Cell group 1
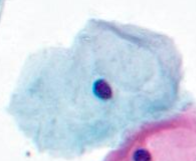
Gynecologic cytology (Pap test).
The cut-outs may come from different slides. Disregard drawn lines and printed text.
The finding here is superficial squamous cell(s).
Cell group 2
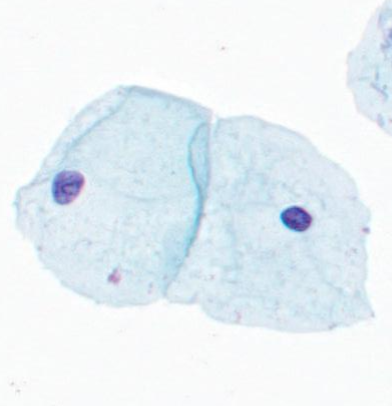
Read as intermediate squamous cell(s).
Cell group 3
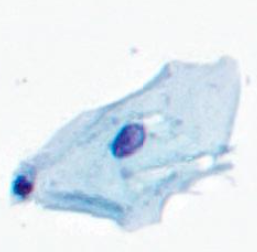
Intermediate squamous cell(s). Category: normal cellular component.
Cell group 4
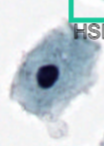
The finding here is intermediate squamous cell(s).
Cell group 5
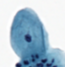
Squamous metaplasia.
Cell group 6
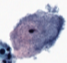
Read as shift in flora suggestive of bacterial vaginosis.
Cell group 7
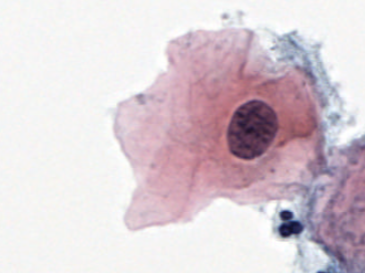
The finding here is squamous cell(s) with repair.
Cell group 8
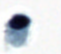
Interpretation: endocervical glandular cell(s).